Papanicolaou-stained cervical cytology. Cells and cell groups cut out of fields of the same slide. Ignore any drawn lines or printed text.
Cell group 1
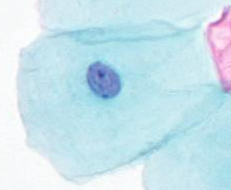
Intermediate squamous cell(s).
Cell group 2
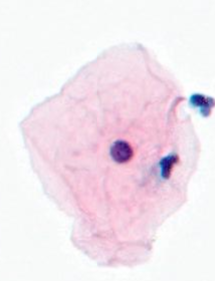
Interpretation: superficial squamous cell(s).
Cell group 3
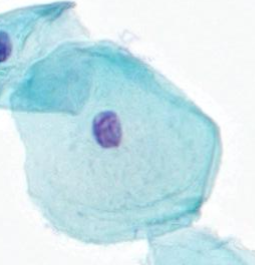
Interpretation: intermediate squamous cell(s).
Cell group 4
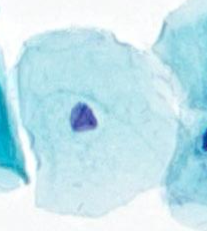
Seen here: intermediate squamous cell(s) (category: normal cellular component).